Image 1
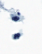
Papanicolaou-stained cervical cytology.
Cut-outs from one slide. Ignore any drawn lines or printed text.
This shows polymorphonuclear neutrophil(s).
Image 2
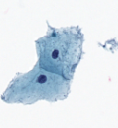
The finding here is intermediate squamous cell(s).
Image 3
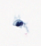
Interpretation: polymorphonuclear neutrophil(s).
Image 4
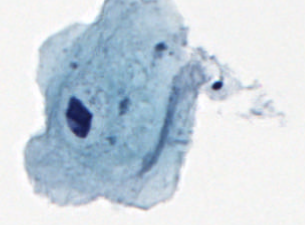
Seen here: intermediate squamous cell(s) (category: normal cellular component).
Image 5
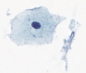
Interpretation: intermediate squamous cell(s).
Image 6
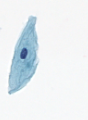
Seen here: intermediate squamous cell(s) (category: normal cellular component).
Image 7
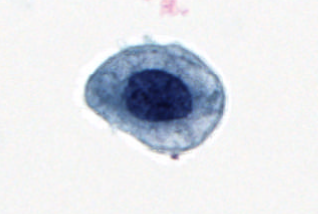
Seen here: atypical squamous cells of undetermined significance (ASC-US) (category: epithelial cell abnormality, squamous).
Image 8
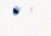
Polymorphonuclear neutrophil(s).